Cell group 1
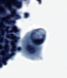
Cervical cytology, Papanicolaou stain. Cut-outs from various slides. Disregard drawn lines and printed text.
The finding here is squamous metaplasia.
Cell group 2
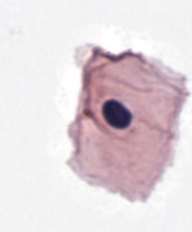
This shows superficial squamous cell(s).
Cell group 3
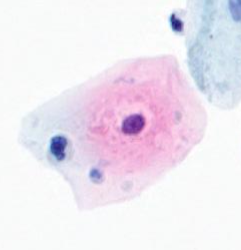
Superficial squamous cell(s).